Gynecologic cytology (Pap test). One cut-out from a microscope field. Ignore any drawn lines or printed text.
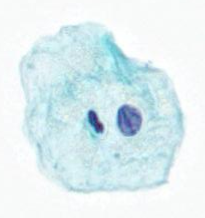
The finding here is intermediate squamous cell(s).